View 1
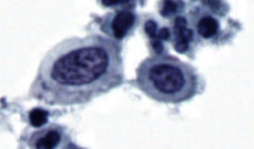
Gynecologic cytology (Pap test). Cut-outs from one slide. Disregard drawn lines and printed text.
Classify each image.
The finding here is high-grade squamous intraepithelial lesion (HSIL).
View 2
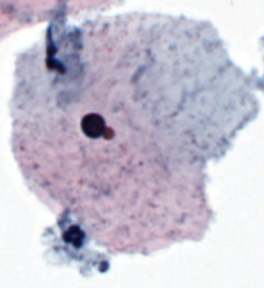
Read as superficial squamous cell(s).